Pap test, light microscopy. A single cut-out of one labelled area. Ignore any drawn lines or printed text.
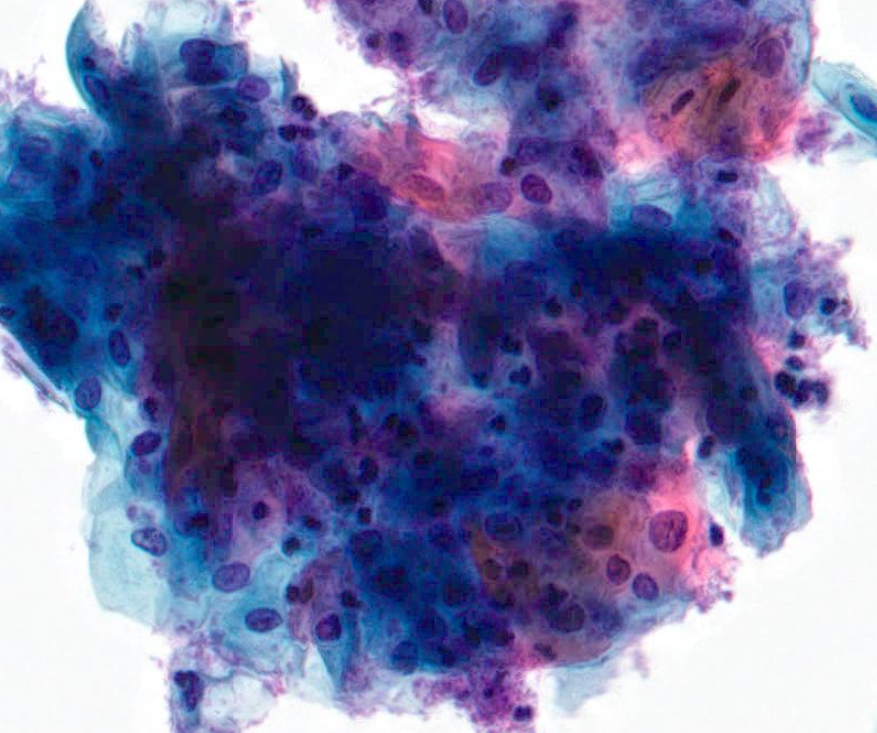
The finding here is keratotic change.